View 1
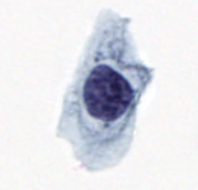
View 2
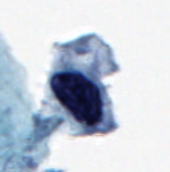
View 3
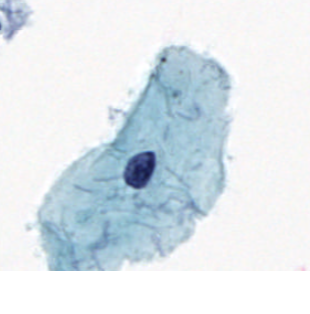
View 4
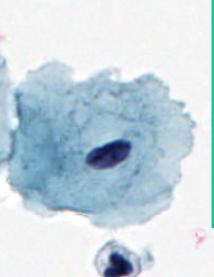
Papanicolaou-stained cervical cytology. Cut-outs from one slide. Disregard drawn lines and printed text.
View 1: atypical squamous cells of undetermined significance (ASC-US)
View 2: ASC-H
View 3: intermediate squamous cell(s)
View 4: intermediate squamous cell(s)